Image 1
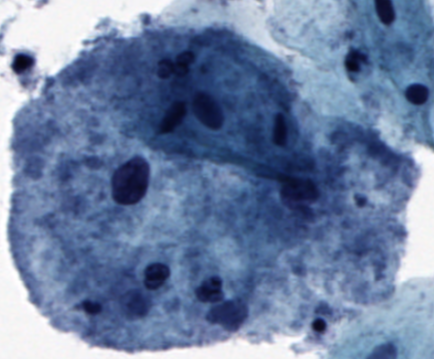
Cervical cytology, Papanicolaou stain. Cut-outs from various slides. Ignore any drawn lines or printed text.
Shift in flora suggestive of bacterial vaginosis.
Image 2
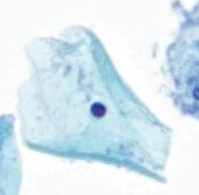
Intermediate squamous cell(s).
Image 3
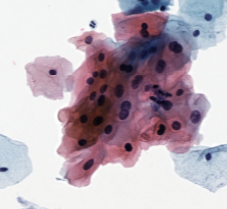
Low-grade squamous intraepithelial lesion (LSIL).
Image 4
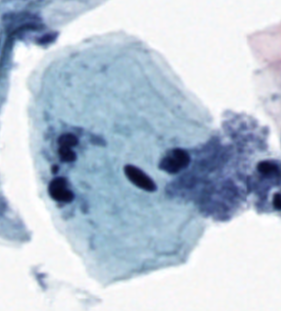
Superficial squamous cell(s).
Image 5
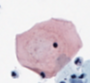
Superficial squamous cell(s).